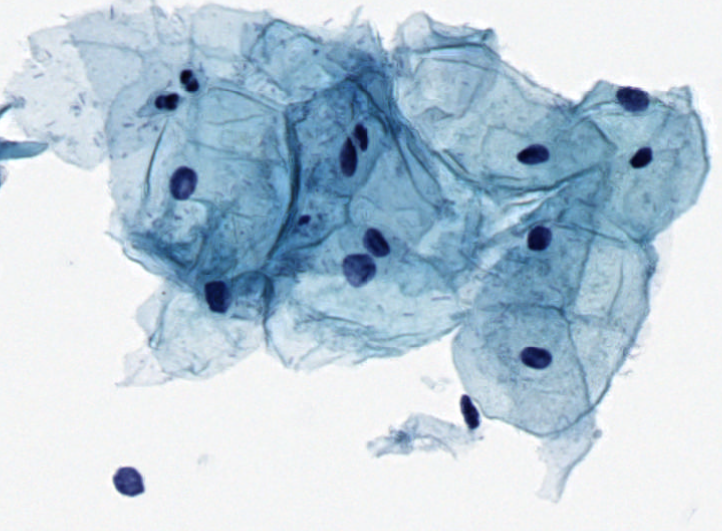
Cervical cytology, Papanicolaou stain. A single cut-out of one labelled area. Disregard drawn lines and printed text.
This shows intermediate squamous cell(s).